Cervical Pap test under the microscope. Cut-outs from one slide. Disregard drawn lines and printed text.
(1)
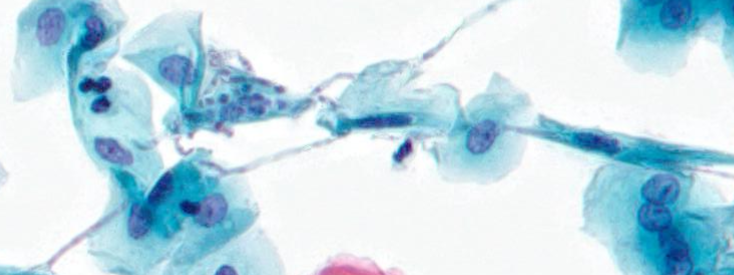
This shows fungal organisms morphologically consistent with Candida spp.
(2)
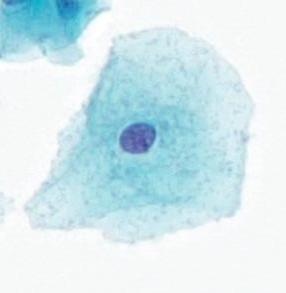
Interpretation: intermediate squamous cell(s).
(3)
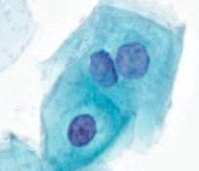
The finding here is intermediate squamous cell(s).
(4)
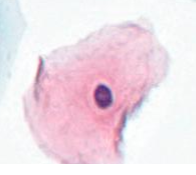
Seen here: superficial squamous cell(s) (category: normal cellular component).